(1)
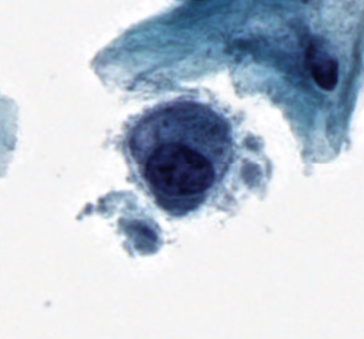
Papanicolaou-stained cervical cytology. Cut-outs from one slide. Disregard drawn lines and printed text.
Read as basal cell(s).
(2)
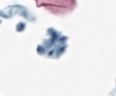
Trichomonas vaginalis.
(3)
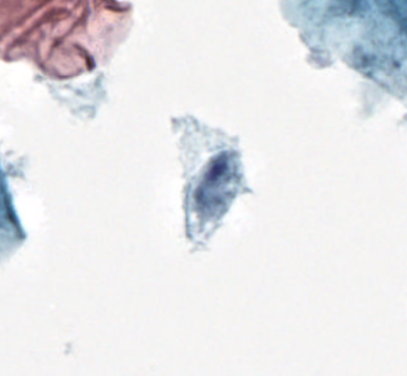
The finding here is Trichomonas vaginalis.
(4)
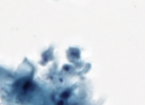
This shows Trichomonas vaginalis.
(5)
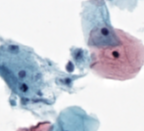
Interpretation: Trichomonas vaginalis.